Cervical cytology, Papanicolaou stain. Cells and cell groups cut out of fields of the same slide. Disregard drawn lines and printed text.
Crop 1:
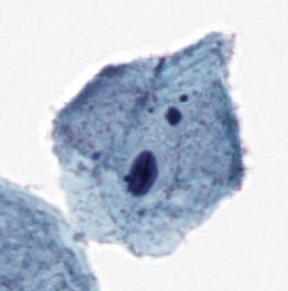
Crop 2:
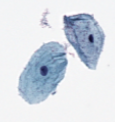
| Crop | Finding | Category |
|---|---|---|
| 1 | intermediate squamous cell(s) | normal cellular component |
| 2 | intermediate squamous cell(s) | normal cellular component |